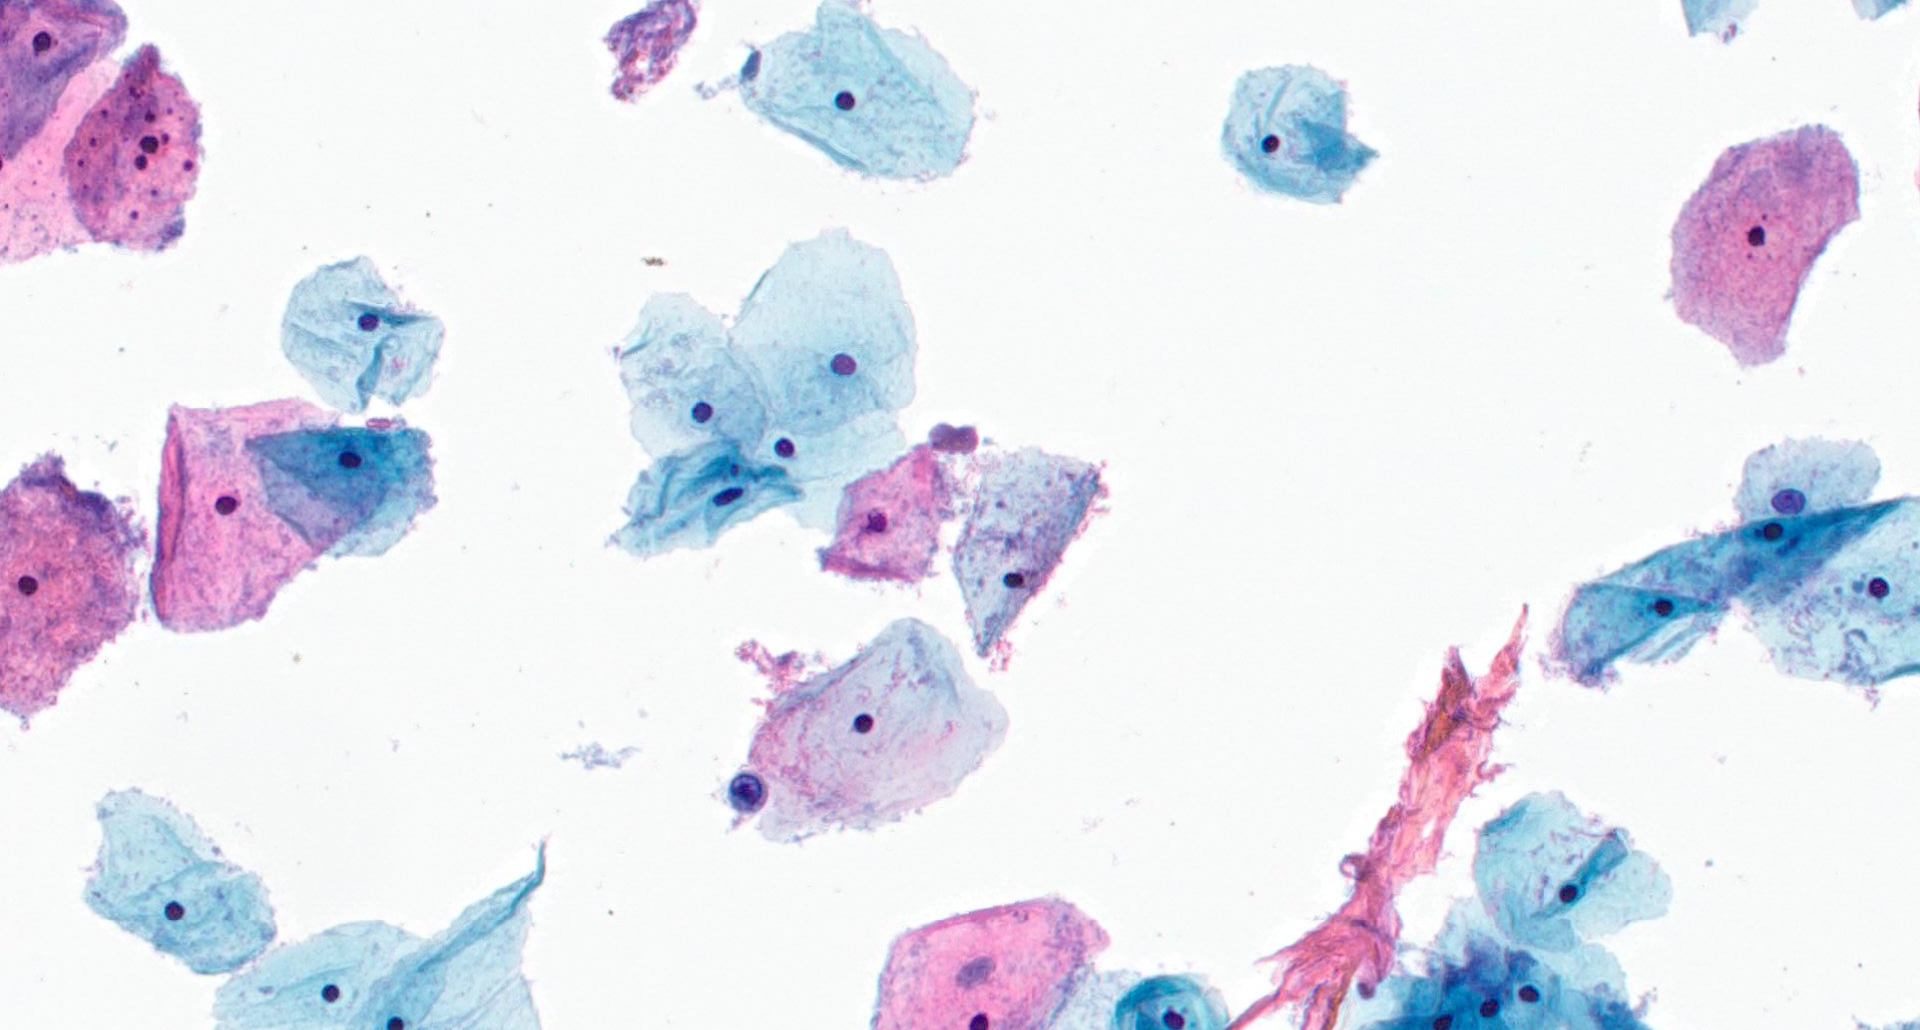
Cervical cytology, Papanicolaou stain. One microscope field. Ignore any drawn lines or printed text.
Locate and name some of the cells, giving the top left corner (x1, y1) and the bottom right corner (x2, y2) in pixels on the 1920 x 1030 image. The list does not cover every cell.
Superficial squamous cell(s) at x1=274, y1=209, x2=468, y2=425
Superficial squamous cell(s) at x1=701, y1=595, x2=1039, y2=880
Gardnerella vaginalis (shift in flora suggestive of bacterial vaginosis) at x1=808, y1=423, x2=985, y2=606
Gardnerella vaginalis (shift in flora suggestive of bacterial vaginosis) at x1=923, y1=408, x2=1142, y2=676
Superficial squamous cell(s) at x1=1623, y1=84, x2=1871, y2=402